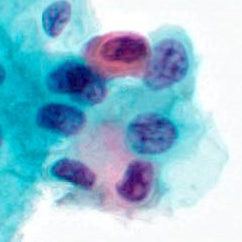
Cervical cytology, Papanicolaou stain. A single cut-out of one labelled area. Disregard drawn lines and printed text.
Finding: ASC-H
Category: epithelial cell abnormality, squamous